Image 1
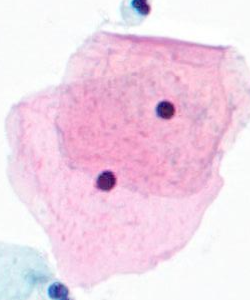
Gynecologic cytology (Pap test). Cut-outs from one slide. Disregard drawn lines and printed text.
Finding: superficial squamous cell(s)
Category: normal cellular component
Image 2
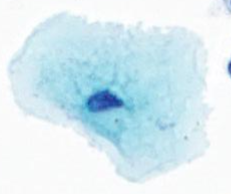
Finding: intermediate squamous cell(s)
Category: normal cellular component
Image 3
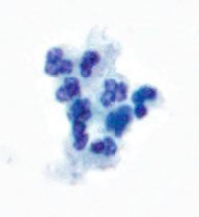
Finding: polymorphonuclear neutrophil(s)
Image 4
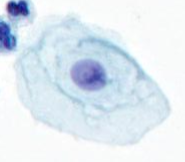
Finding: intermediate squamous cell(s)
Category: normal cellular component
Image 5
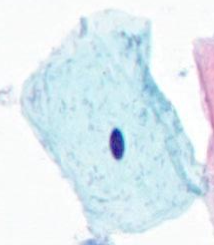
Finding: superficial squamous cell(s)
Category: normal cellular component
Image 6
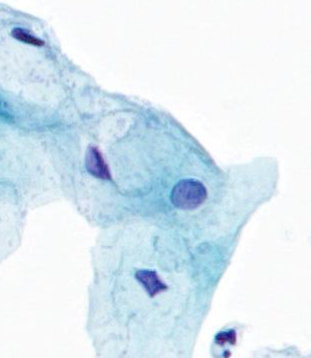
Finding: intermediate squamous cell(s)
Category: normal cellular component